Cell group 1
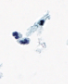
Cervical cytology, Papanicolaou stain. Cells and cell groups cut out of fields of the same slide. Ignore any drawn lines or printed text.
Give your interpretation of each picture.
Read as neutrophil(s).
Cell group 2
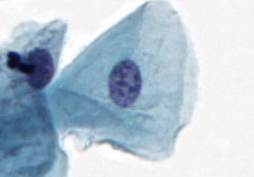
The finding here is intermediate squamous cell(s).